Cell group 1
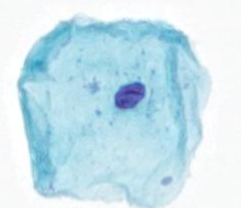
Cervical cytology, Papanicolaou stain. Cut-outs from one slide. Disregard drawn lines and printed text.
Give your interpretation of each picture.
Seen here: intermediate squamous cell(s) (category: normal cellular component).
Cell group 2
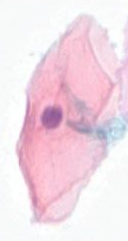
Superficial squamous cell(s).
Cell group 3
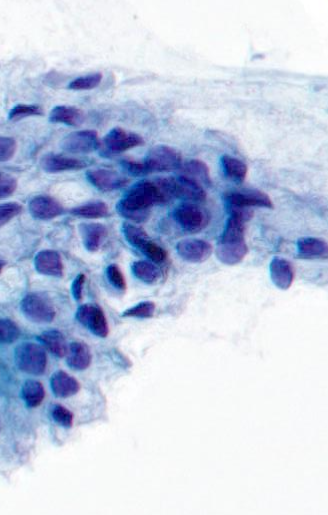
Seen here: endocervical glandular cell(s) (category: normal cellular component).
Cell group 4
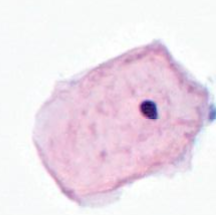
Superficial squamous cell(s). Category: normal cellular component.
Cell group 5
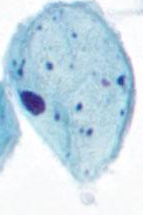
The finding here is superficial squamous cell(s).
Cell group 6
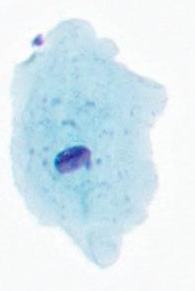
Interpretation: intermediate squamous cell(s).